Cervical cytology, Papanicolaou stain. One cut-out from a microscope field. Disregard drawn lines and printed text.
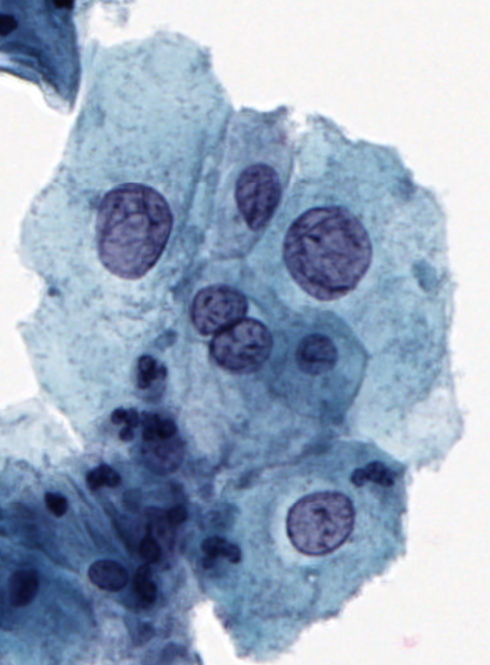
Finding: low-grade squamous intraepithelial lesion (LSIL)
Category: epithelial cell abnormality, squamous